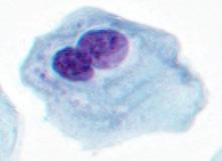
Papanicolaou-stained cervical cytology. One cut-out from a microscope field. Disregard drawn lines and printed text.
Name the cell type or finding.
Low-grade squamous intraepithelial lesion (LSIL).